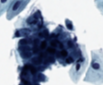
Pap test, light microscopy.
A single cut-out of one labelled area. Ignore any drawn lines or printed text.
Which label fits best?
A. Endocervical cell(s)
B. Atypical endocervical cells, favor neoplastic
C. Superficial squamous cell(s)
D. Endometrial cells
A. Endocervical cell(s)